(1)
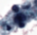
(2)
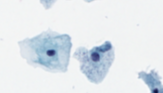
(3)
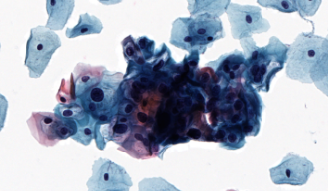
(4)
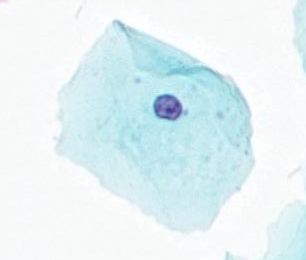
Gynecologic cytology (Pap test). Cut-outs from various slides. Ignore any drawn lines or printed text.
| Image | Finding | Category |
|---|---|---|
| 1 | histiocyte(s) | - |
| 2 | intermediate squamous cell(s) | normal cellular component |
| 3 | LSIL | epithelial cell abnormality, squamous |
| 4 | intermediate squamous cell(s) | normal cellular component |